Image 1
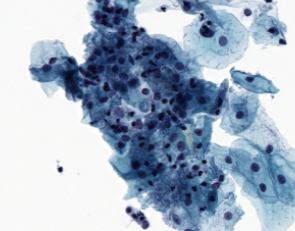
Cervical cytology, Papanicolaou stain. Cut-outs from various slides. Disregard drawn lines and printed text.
This shows neutrophil(s).
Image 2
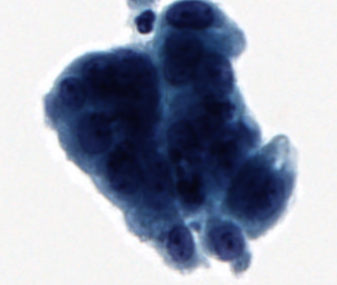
Interpretation: endocervical cells with repair.
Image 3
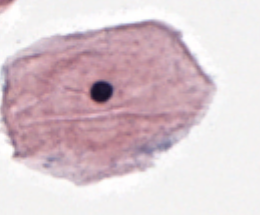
This shows superficial squamous cell(s).
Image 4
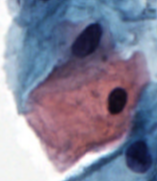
Seen here: superficial squamous cell(s) (category: normal cellular component).
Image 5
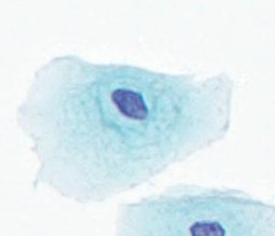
Seen here: intermediate squamous cell(s) (category: normal cellular component).
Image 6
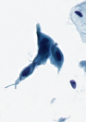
Seen here: squamous metaplasia (category: non-neoplastic finding).